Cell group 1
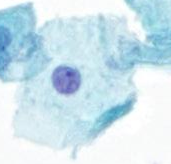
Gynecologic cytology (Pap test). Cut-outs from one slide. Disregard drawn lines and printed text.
{"finding": "intermediate squamous cell(s)", "category": "normal cellular component"}
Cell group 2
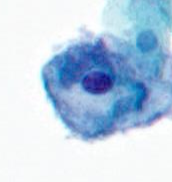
{"finding": "Gardnerella vaginalis", "category": "organism"}
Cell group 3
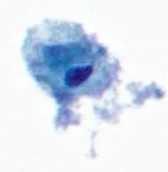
{"finding": "Gardnerella vaginalis", "category": "organism"}
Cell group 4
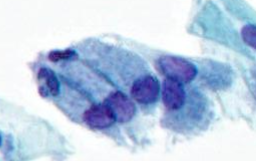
{"finding": "endocervical cell(s)", "category": "normal cellular component"}
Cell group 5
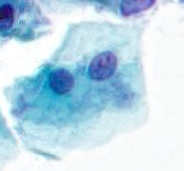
{"finding": "intermediate squamous cell(s)", "category": "normal cellular component"}